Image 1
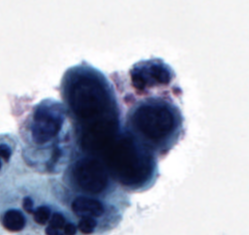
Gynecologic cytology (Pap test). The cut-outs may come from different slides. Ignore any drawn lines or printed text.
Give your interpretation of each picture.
This shows atypical squamous cells, cannot exclude HSIL (ASC-H).
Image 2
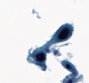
Interpretation: squamous metaplasia.
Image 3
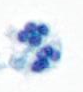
The finding here is polymorphonuclear neutrophil(s).
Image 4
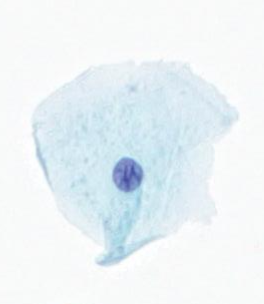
Interpretation: intermediate squamous cell(s).
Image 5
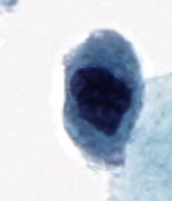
Interpretation: atypical squamous cells, cannot exclude HSIL (ASC-H).